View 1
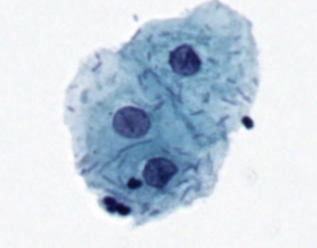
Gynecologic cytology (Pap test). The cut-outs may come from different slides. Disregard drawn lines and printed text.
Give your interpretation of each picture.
Seen here: parabasal cell(s) (category: normal cellular component).
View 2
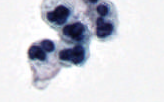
Read as neutrophil(s).
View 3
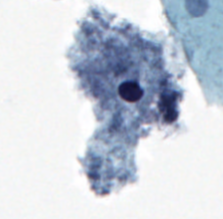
Read as Gardnerella vaginalis.
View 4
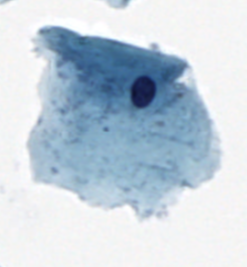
Interpretation: intermediate squamous cell(s).
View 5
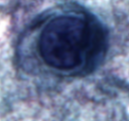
Adenocarcinoma, not otherwise specified.
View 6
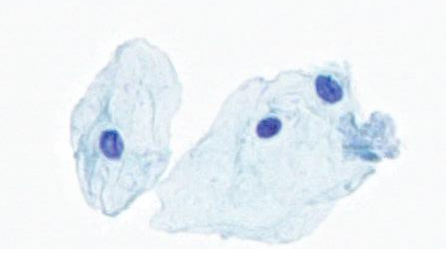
Superficial squamous cell(s).
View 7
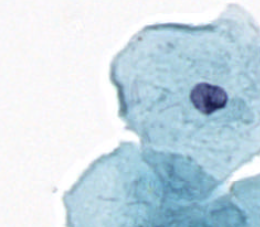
Interpretation: intermediate squamous cell(s).
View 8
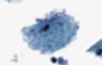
Read as Gardnerella vaginalis.